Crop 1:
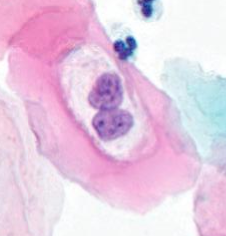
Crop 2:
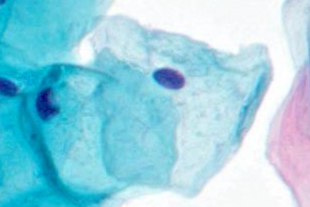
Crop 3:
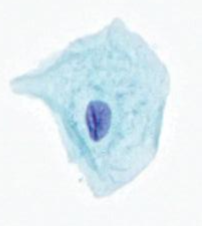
Cervical cytology, Papanicolaou stain.
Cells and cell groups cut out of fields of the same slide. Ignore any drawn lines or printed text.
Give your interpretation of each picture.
Crop 1: low-grade squamous intraepithelial lesion (LSIL)
Crop 2: intermediate squamous cell(s)
Crop 3: intermediate squamous cell(s)